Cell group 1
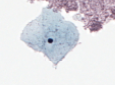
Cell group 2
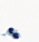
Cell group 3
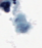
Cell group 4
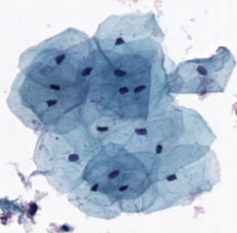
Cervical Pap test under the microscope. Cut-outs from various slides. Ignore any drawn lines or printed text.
{"cell_group_1": "superficial squamous cell(s)", "cell_group_2": "neutrophil(s)", "cell_group_3": "Trichomonas vaginalis", "cell_group_4": "intermediate squamous cell(s)"}